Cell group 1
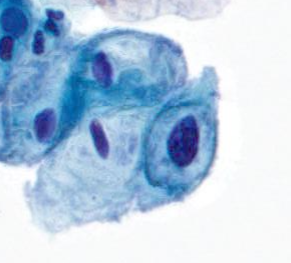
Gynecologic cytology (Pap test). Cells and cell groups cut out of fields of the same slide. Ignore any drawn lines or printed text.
Seen here: low-grade squamous intraepithelial lesion (LSIL) (category: epithelial cell abnormality, squamous).
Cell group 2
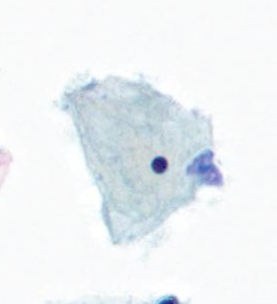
Interpretation: superficial squamous cell(s).
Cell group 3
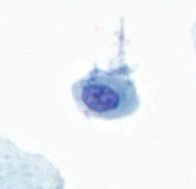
Parabasal cell(s).
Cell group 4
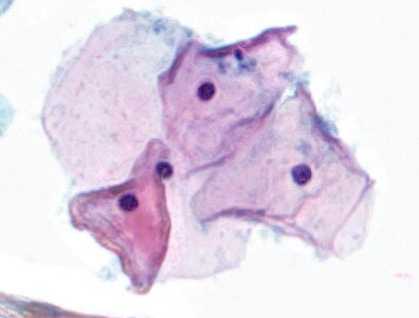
This shows superficial squamous cell(s).
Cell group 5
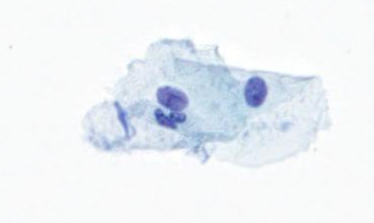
Seen here: intermediate squamous cell(s) (category: normal cellular component).
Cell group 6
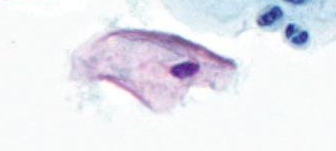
Seen here: superficial squamous cell(s) (category: normal cellular component).